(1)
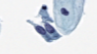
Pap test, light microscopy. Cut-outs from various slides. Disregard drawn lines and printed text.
{"finding": "endocervical cell(s)", "category": "normal cellular component"}
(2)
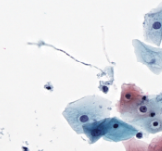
{"finding": "Candida spp.", "category": "organism"}
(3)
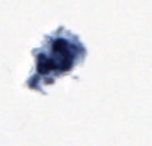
{"finding": "neutrophil(s)"}